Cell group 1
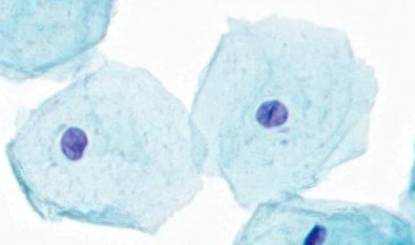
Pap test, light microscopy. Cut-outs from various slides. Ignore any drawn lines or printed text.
Intermediate squamous cell(s). Category: normal cellular component.
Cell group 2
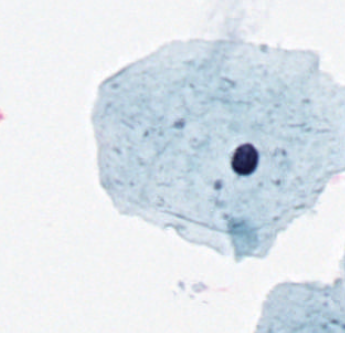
Read as superficial squamous cell(s).
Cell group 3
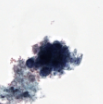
Seen here: high-grade squamous intraepithelial lesion (HSIL) (category: epithelial cell abnormality, squamous).
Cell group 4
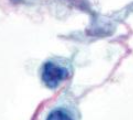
The finding here is polymorphonuclear neutrophil(s).
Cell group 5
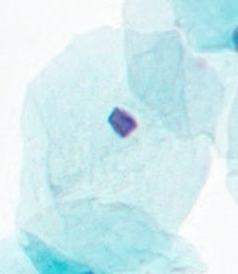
The finding here is intermediate squamous cell(s).